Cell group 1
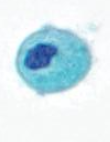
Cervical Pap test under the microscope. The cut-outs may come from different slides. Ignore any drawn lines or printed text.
Interpretation: squamous metaplasia.
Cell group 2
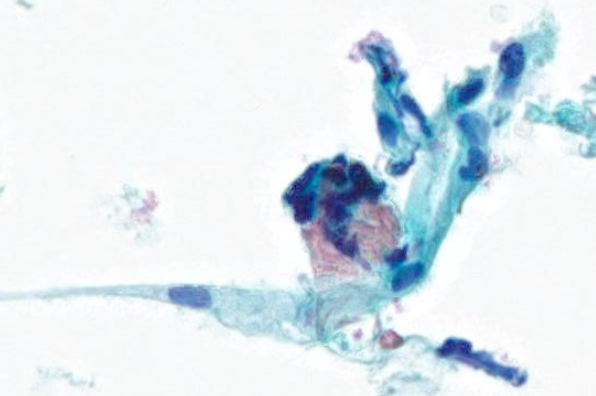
Interpretation: squamous metaplasia.
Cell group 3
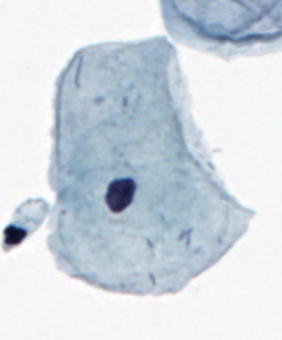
Intermediate squamous cell(s).
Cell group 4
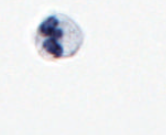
Interpretation: polymorphonuclear neutrophil(s).